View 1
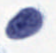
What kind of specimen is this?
Papanicolaou-stained cervical cytology.
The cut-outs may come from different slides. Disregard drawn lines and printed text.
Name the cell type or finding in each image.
Interpretation: lymphocyte(s).
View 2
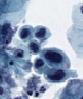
Interpretation: HSIL.
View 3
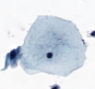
Superficial squamous cell(s).